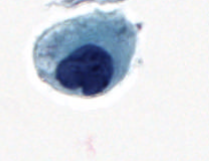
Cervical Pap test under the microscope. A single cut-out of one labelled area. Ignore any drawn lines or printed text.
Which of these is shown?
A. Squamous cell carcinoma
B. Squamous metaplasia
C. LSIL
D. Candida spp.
B. Squamous metaplasia